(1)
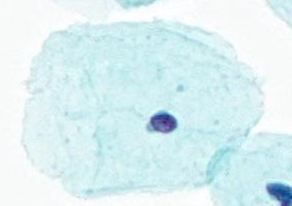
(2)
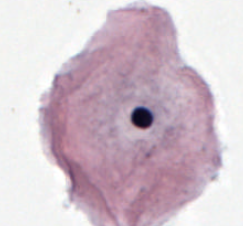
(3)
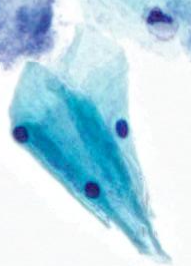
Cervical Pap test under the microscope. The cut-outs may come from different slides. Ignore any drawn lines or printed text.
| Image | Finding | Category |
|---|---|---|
| 1 | superficial squamous cell(s) | normal cellular component |
| 2 | superficial squamous cell(s) | normal cellular component |
| 3 | intermediate squamous cell(s) | normal cellular component |